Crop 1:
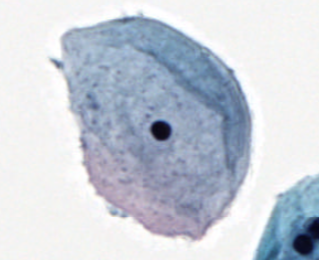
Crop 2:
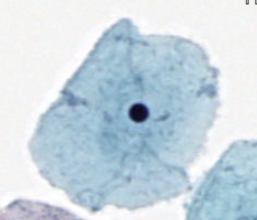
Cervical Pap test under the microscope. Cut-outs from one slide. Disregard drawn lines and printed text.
Crop 1: superficial squamous cell(s)
Crop 2: superficial squamous cell(s)